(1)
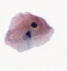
Cervical cytology, Papanicolaou stain.
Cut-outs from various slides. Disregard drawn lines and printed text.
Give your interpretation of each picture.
Superficial squamous cell(s).
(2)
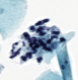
Interpretation: neutrophil(s).
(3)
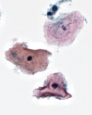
Seen here: superficial squamous cell(s) (category: normal cellular component).
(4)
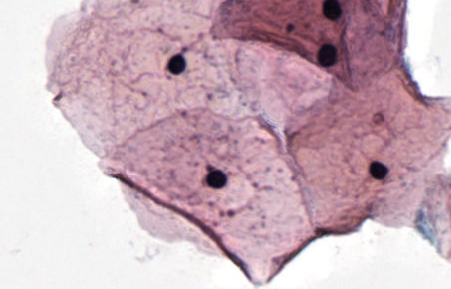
Seen here: superficial squamous cell(s) (category: normal cellular component).
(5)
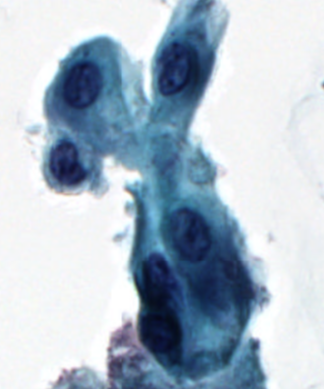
Squamous metaplasia.